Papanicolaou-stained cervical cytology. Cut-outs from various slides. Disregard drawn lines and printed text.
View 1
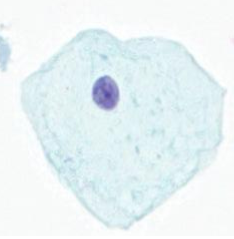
Finding: intermediate squamous cell(s)
Category: normal cellular component
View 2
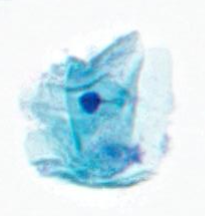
Finding: intermediate squamous cell(s)
Category: normal cellular component
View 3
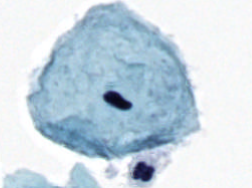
Finding: superficial squamous cell(s)
Category: normal cellular component
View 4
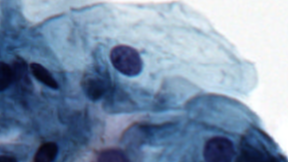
Finding: intermediate squamous cell(s)
Category: normal cellular component
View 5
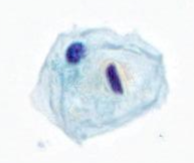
Finding: intermediate squamous cell(s)
Category: normal cellular component